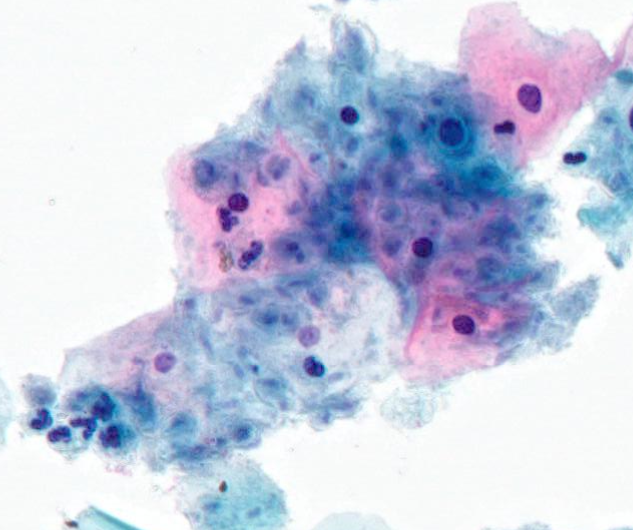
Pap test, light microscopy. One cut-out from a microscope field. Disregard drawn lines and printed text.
Seen here: Trichomonas vaginalis (category: organism).